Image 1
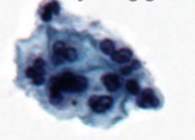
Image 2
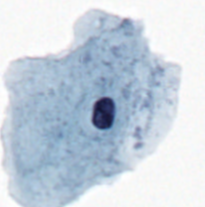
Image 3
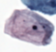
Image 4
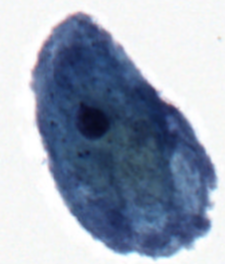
Cervical cytology, Papanicolaou stain.
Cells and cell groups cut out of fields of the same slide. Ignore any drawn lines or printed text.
Image 1: neutrophil(s)
Image 2: intermediate squamous cell(s)
Image 3: superficial squamous cell(s)
Image 4: shift in flora suggestive of bacterial vaginosis